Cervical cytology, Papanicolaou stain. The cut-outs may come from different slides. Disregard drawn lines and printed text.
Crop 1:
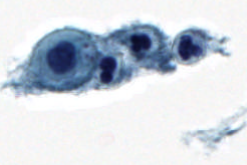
Parabasal cell(s). Category: normal cellular component.
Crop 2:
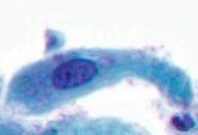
The finding here is ASC-H.
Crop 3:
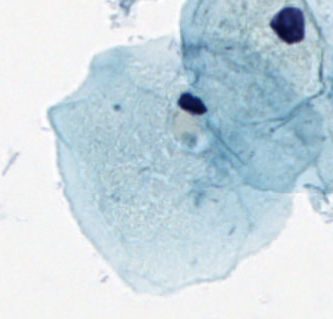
Seen here: superficial squamous cell(s) (category: normal cellular component).